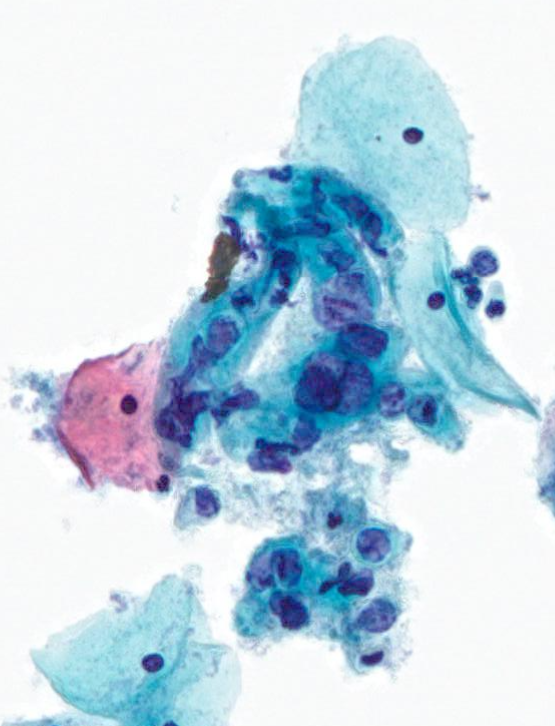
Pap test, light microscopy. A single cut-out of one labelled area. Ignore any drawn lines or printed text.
{"finding": "HSV-infected cell(s)", "category": "organism"}